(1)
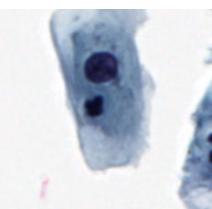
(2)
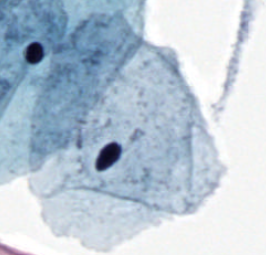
Papanicolaou-stained cervical cytology.
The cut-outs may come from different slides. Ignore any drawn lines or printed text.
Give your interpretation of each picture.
Image 1: intermediate squamous cell(s)
Image 2: superficial squamous cell(s)